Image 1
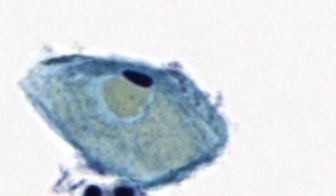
Cervical cytology, Papanicolaou stain.
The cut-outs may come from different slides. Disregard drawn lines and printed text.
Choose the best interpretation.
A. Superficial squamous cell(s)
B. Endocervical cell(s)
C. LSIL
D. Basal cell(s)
A. Superficial squamous cell(s)
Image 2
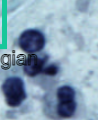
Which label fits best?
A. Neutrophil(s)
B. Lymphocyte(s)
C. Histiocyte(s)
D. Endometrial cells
A. Neutrophil(s)
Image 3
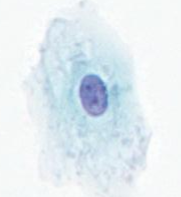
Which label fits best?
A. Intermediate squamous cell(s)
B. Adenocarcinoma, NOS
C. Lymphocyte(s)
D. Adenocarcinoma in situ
A. Intermediate squamous cell(s)